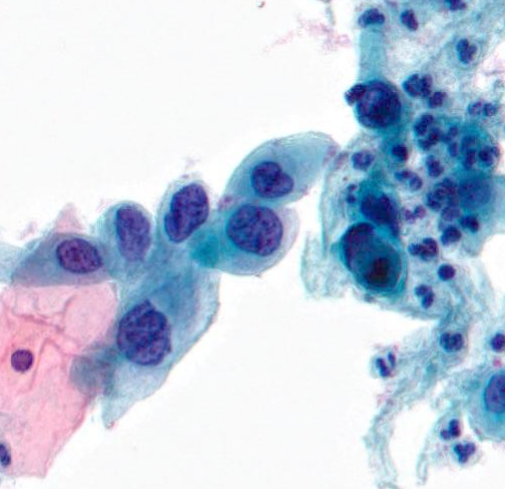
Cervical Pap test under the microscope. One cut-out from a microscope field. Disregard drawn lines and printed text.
{"finding": "HSIL", "category": "epithelial cell abnormality, squamous"}